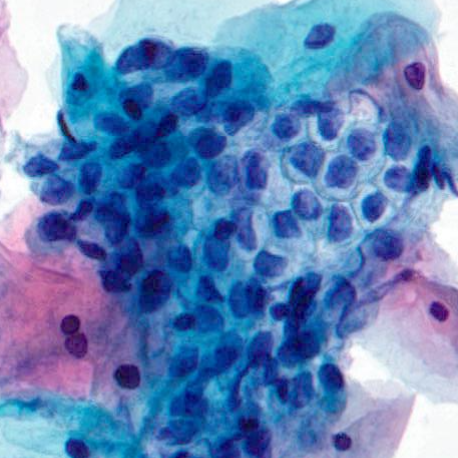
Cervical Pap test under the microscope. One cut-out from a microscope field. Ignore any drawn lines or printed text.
Finding: endocervical cell(s)
Category: normal cellular component